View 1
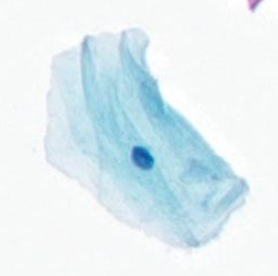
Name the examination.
Cervical Pap test under the microscope.
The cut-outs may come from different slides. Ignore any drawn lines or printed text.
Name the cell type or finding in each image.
Superficial squamous cell(s).
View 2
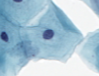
Interpretation: intermediate squamous cell(s).
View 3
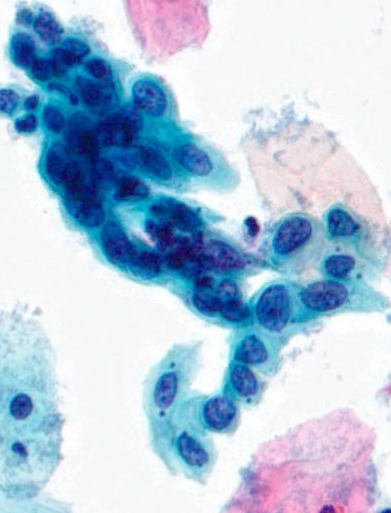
The finding here is squamous metaplasia.
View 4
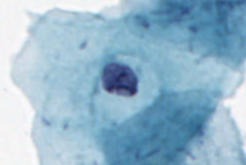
Seen here: intermediate squamous cell(s) (category: normal cellular component).
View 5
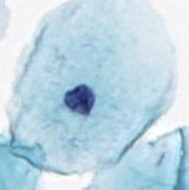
The finding here is intermediate squamous cell(s).